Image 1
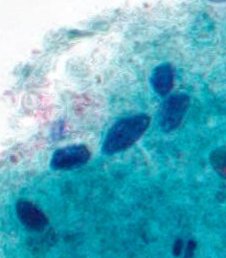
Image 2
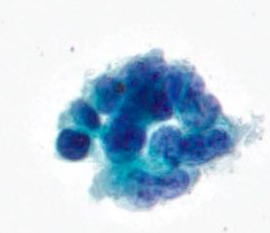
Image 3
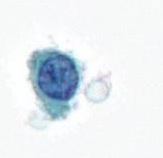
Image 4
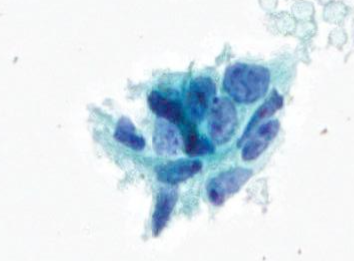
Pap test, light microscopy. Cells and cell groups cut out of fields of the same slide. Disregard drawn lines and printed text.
{"image_1": "ASC-H", "image_2": "HSIL", "image_3": "HSIL", "image_4": "ASC-H"}